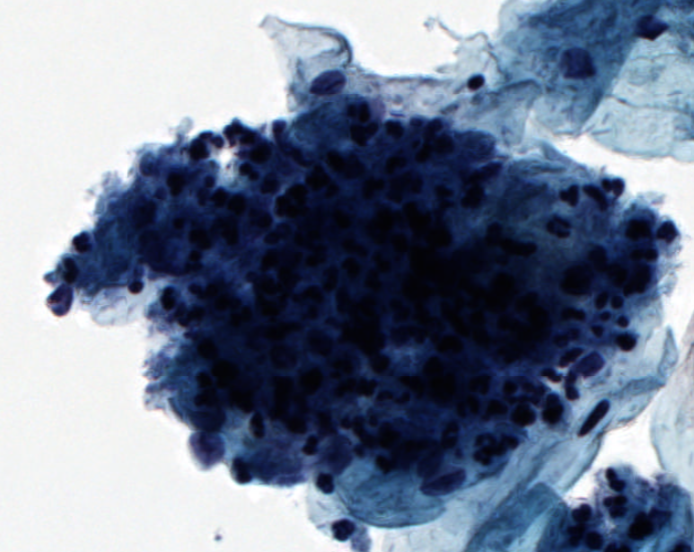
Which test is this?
Gynecologic cytology (Pap test).
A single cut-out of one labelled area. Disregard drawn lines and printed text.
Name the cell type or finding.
Polymorphonuclear neutrophil(s).